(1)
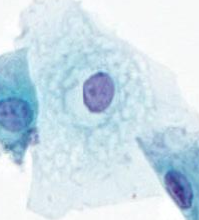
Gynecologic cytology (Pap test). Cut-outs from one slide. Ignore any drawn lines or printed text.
This shows intermediate squamous cell(s).
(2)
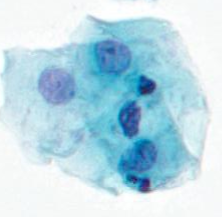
Intermediate squamous cell(s).
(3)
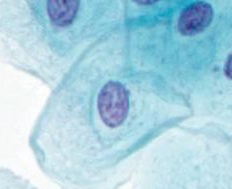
Read as squamous cell(s) with a perinuclear halo.
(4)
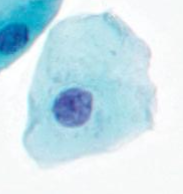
This shows intermediate squamous cell(s).